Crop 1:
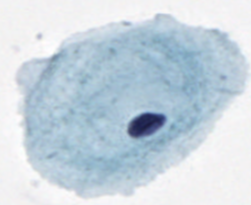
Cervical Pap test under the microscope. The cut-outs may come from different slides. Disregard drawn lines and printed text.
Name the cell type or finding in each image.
Interpretation: superficial squamous cell(s).
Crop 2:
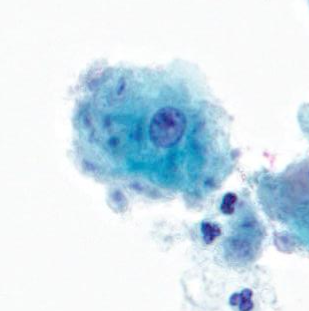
This shows Trichomonas vaginalis.
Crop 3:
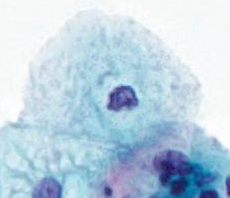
Intermediate squamous cell(s). Category: normal cellular component.
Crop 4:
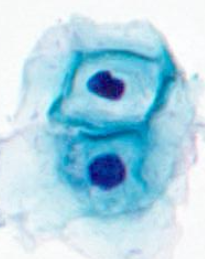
This shows low-grade squamous intraepithelial lesion (LSIL).
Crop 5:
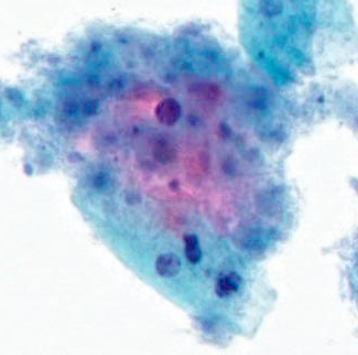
Interpretation: Trichomonas vaginalis.
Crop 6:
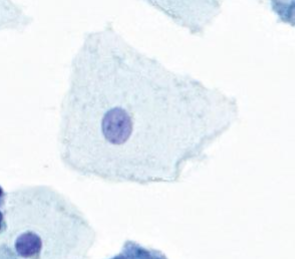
Interpretation: intermediate squamous cell(s).
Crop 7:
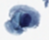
Read as parabasal cell(s).
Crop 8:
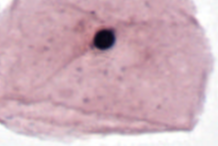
This shows superficial squamous cell(s).